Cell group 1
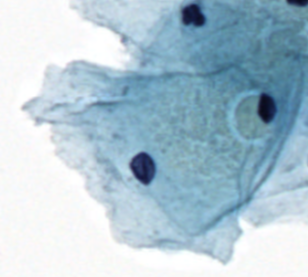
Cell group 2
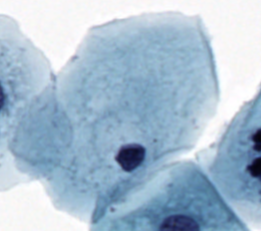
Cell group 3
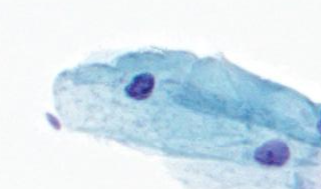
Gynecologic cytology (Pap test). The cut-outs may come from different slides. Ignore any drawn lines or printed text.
Cell group 1: intermediate squamous cell(s)
Cell group 2: superficial squamous cell(s)
Cell group 3: intermediate squamous cell(s)